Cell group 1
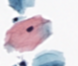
Pap test, light microscopy.
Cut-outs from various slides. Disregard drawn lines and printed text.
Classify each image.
Superficial squamous cell(s). Category: normal cellular component.
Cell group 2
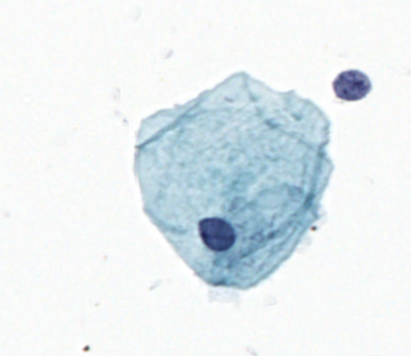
Interpretation: intermediate squamous cell(s).
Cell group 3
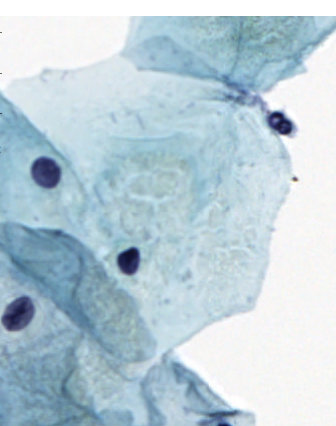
Read as superficial squamous cell(s).
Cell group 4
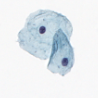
This shows superficial squamous cell(s).
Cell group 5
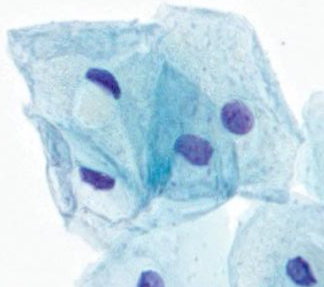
This shows intermediate squamous cell(s).
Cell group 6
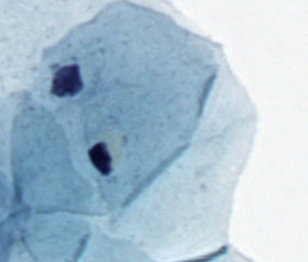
This shows superficial squamous cell(s).
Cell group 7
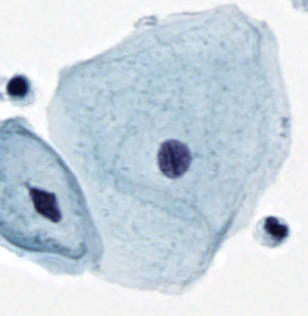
Intermediate squamous cell(s).
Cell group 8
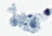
This shows Trichomonas vaginalis.